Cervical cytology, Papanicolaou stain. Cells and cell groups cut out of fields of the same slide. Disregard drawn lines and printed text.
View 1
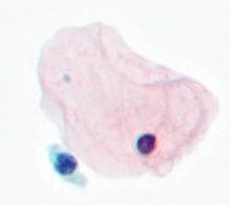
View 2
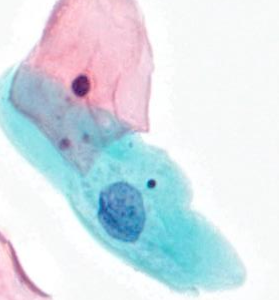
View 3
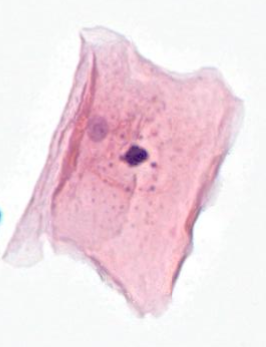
View 1: superficial squamous cell(s)
View 2: low-grade squamous intraepithelial lesion (LSIL)
View 3: superficial squamous cell(s)